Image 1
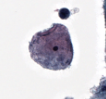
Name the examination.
Gynecologic cytology (Pap test).
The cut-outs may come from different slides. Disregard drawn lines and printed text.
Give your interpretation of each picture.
Read as Gardnerella vaginalis.
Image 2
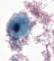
Interpretation: squamous metaplasia.
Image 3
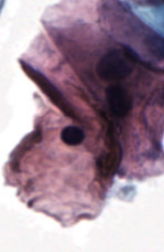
Superficial squamous cell(s).